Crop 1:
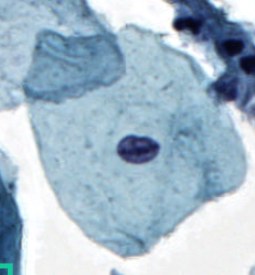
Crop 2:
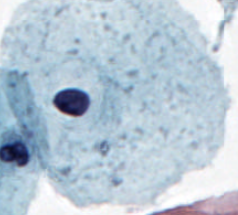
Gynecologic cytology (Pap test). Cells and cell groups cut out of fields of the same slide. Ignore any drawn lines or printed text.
Crop 1: intermediate squamous cell(s)
Crop 2: intermediate squamous cell(s)